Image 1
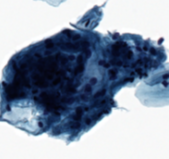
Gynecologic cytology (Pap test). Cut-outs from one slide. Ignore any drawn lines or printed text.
Read as polymorphonuclear neutrophil(s).
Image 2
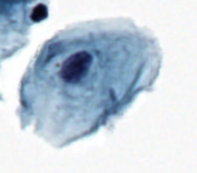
The finding here is intermediate squamous cell(s).